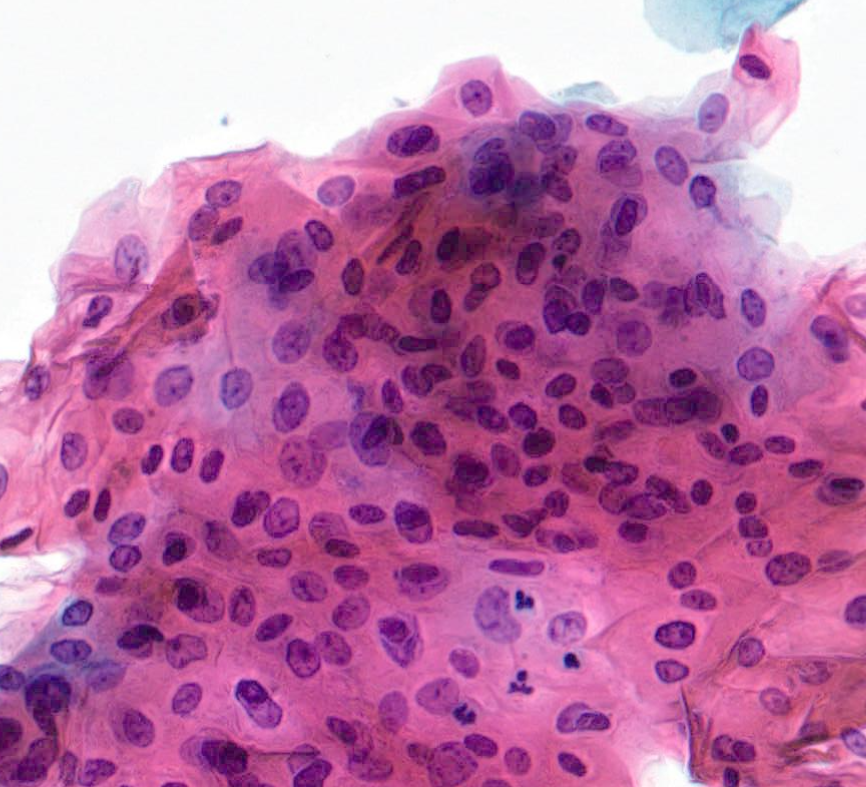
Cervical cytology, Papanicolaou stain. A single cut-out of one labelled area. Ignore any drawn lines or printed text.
Read as ASC-US.